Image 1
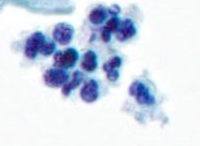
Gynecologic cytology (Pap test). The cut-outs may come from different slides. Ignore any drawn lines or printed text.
Finding: neutrophil(s)
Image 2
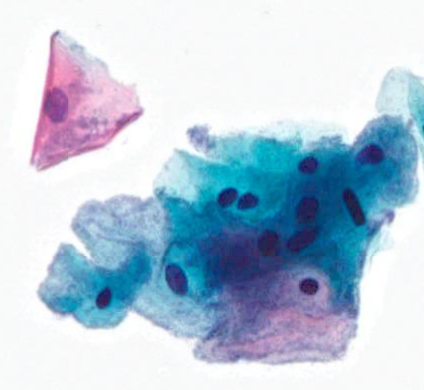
Finding: intermediate squamous cell(s)
Category: normal cellular component
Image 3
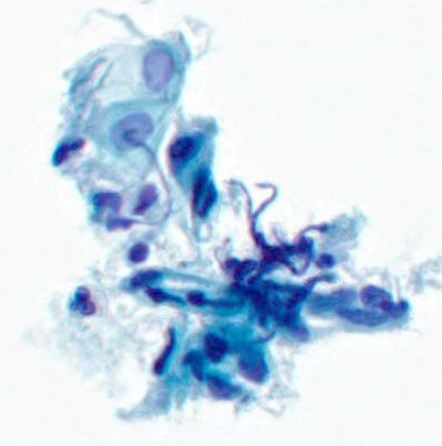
Finding: parabasal cell(s)
Category: normal cellular component
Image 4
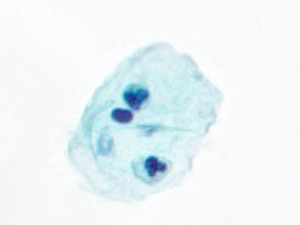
Finding: superficial squamous cell(s)
Category: normal cellular component
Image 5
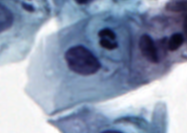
Finding: intermediate squamous cell(s)
Category: normal cellular component
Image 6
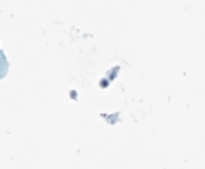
Finding: Trichomonas vaginalis
Category: organism